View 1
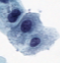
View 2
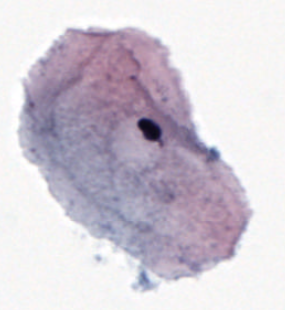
Cervical Pap test under the microscope.
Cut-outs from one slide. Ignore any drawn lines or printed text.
View 1: atypical squamous cells of undetermined significance (ASC-US)
View 2: superficial squamous cell(s)